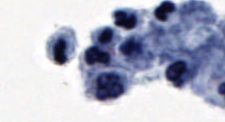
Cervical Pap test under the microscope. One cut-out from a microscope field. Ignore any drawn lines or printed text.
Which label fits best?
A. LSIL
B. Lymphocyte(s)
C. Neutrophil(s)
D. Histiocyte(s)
C. Neutrophil(s)